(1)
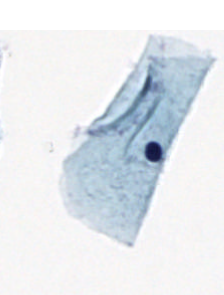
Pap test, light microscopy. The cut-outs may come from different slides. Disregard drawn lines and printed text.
The finding here is superficial squamous cell(s).
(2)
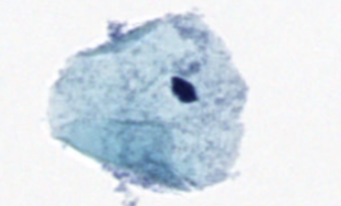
Superficial squamous cell(s).